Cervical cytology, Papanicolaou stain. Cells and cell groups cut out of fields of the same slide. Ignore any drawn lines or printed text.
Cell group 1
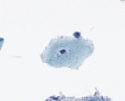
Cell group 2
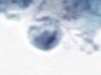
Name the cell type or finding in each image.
Cell group 1: squamous cell(s) with a perinuclear halo
Cell group 2: Trichomonas vaginalis